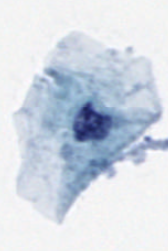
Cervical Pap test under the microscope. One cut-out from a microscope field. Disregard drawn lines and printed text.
Read as intermediate squamous cell(s).